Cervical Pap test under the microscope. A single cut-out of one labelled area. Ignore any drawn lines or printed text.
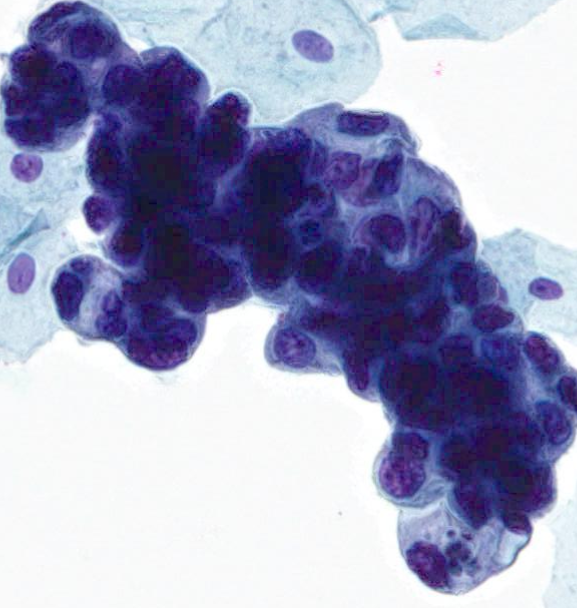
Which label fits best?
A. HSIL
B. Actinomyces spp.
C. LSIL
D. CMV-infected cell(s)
A. HSIL